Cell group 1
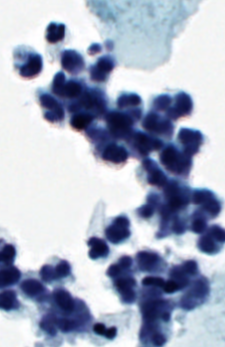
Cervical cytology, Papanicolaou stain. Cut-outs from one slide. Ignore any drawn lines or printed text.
This shows neutrophil(s).
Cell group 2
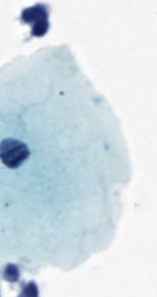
The finding here is intermediate squamous cell(s).
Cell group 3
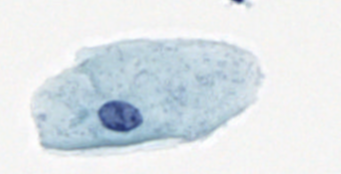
Seen here: intermediate squamous cell(s) (category: normal cellular component).
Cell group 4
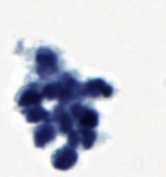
Read as neutrophil(s).
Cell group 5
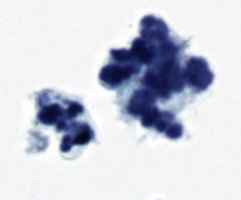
This shows neutrophil(s).